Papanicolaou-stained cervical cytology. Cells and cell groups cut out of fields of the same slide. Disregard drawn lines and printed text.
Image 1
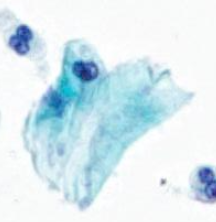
Finding: superficial squamous cell(s)
Category: normal cellular component
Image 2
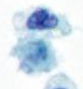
Finding: Trichomonas vaginalis
Category: organism
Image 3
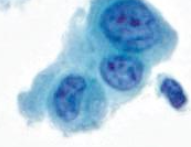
Finding: squamous metaplasia
Category: non-neoplastic finding
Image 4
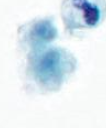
Finding: Trichomonas vaginalis
Category: organism
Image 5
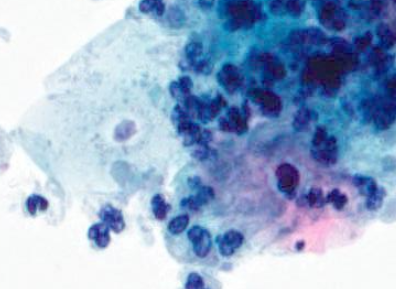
Finding: superficial squamous cell(s)
Category: normal cellular component
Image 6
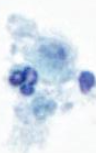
Finding: Trichomonas vaginalis
Category: organism
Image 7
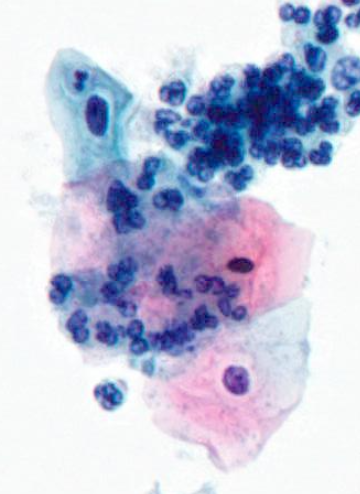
Finding: LSIL
Category: epithelial cell abnormality, squamous
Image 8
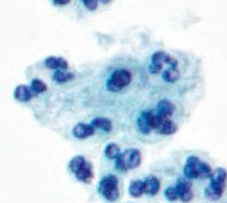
Finding: neutrophil(s)